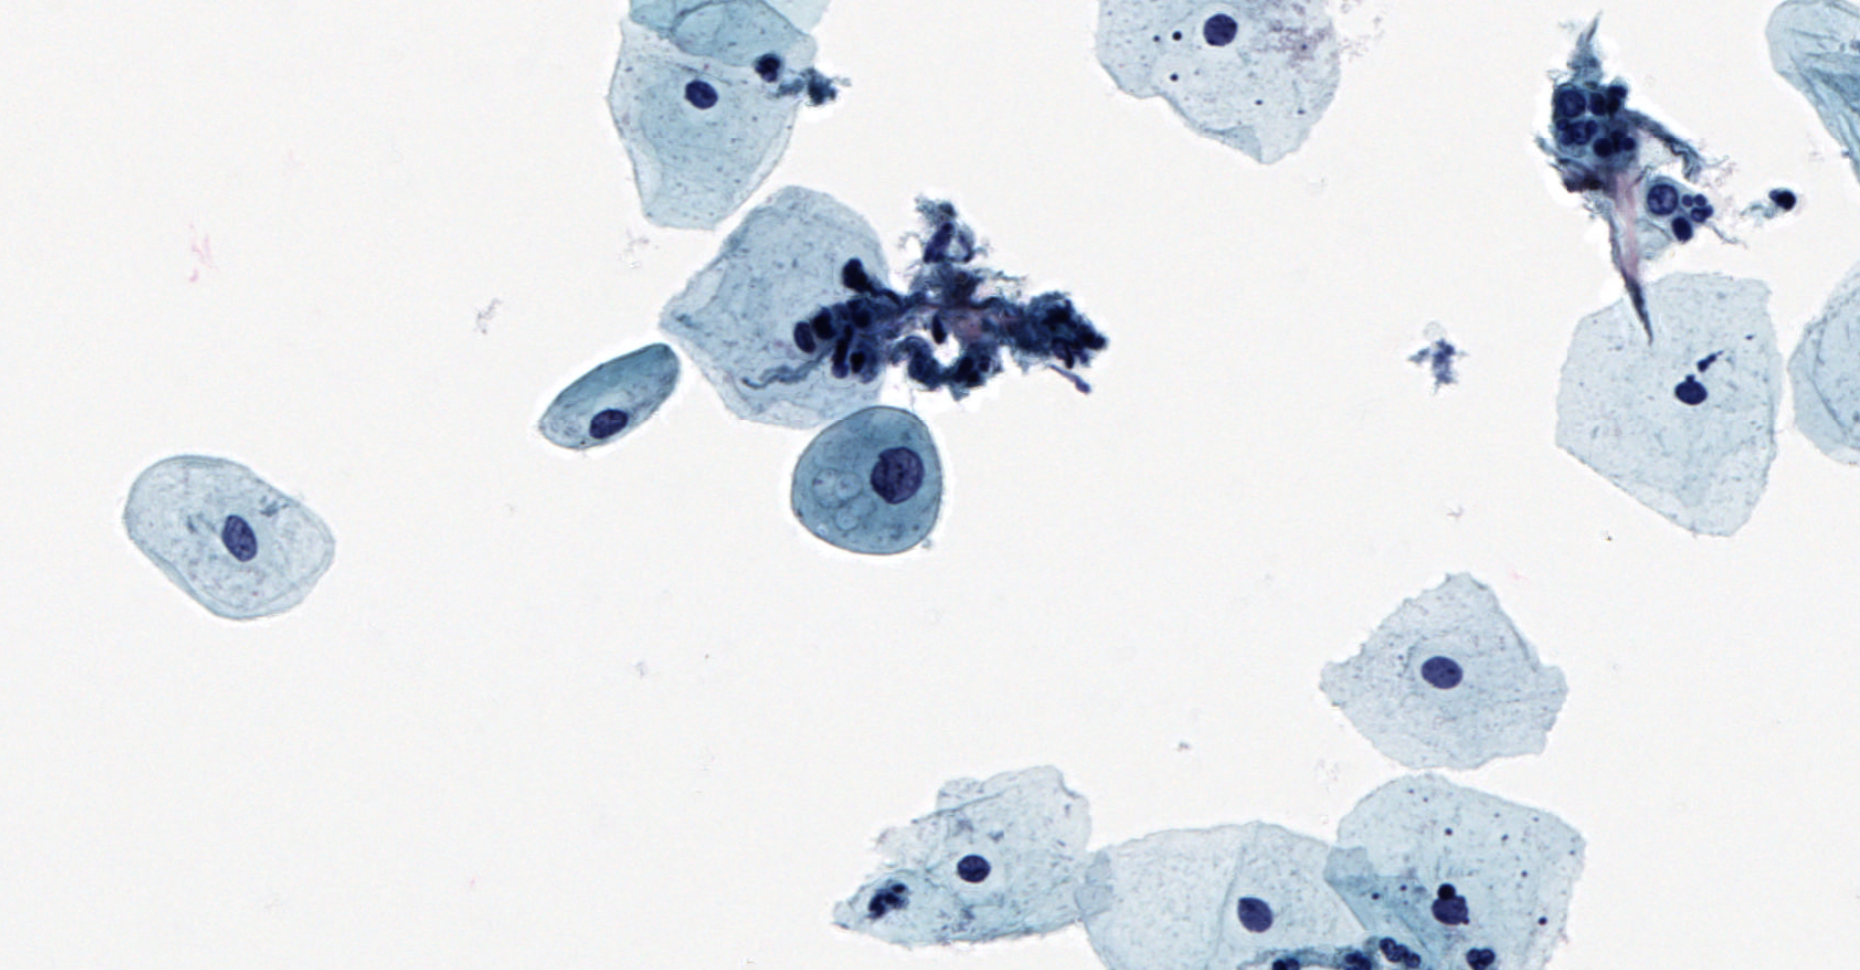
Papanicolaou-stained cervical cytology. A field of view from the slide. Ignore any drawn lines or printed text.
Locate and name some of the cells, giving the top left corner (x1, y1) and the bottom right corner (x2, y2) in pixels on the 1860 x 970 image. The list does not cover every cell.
Intermediate squamous cell(s) at x1=76, y1=416, x2=356, y2=650
Parabasal cell(s) at x1=485, y1=340, x2=721, y2=497
Superficial squamous cell(s) at x1=568, y1=1, x2=900, y2=296
Parabasal cell(s) at x1=739, y1=362, x2=1036, y2=617
Intermediate squamous cell(s) at x1=811, y1=707, x2=1335, y2=967
Intermediate squamous cell(s) at x1=1075, y1=0, x2=1473, y2=211
Intermediate squamous cell(s) at x1=1344, y1=600, x2=1716, y2=965
Superficial squamous cell(s) at x1=1541, y1=254, x2=1860, y2=554